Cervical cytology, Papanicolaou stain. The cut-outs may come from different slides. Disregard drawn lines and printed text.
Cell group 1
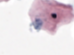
{"finding": "Trichomonas vaginalis", "category": "organism"}
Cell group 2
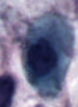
{"finding": "parabasal cell(s)", "category": "normal cellular component"}
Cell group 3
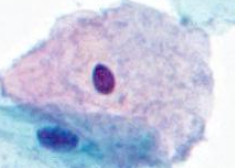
{"finding": "superficial squamous cell(s)", "category": "normal cellular component"}